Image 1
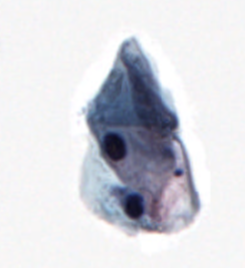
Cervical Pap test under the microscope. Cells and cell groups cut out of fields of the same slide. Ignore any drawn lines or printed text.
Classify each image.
The finding here is superficial squamous cell(s).
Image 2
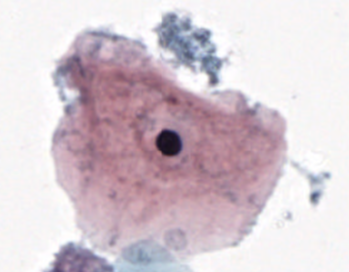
Superficial squamous cell(s).
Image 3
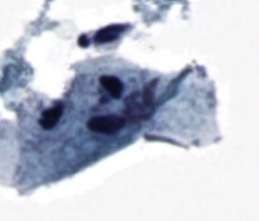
Superficial squamous cell(s). Category: normal cellular component.
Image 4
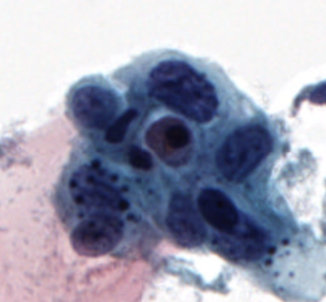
The finding here is ASC-H.
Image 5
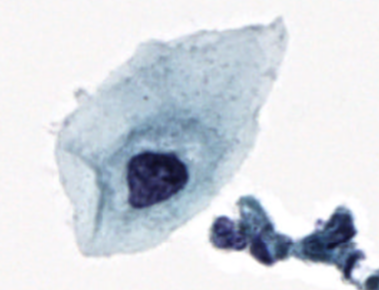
Seen here: low-grade squamous intraepithelial lesion (LSIL) (category: epithelial cell abnormality, squamous).